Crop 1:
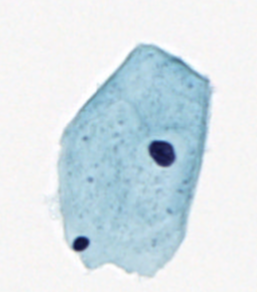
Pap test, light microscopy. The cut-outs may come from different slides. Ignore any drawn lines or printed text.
This shows superficial squamous cell(s).
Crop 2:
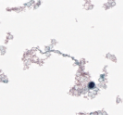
This shows Candida spp.